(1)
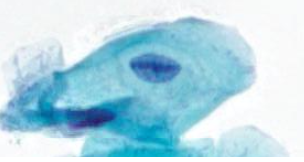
Pap test, light microscopy.
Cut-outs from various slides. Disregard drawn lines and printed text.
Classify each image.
Intermediate squamous cell(s).
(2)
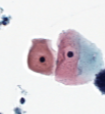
Read as superficial squamous cell(s).
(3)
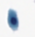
Read as squamous metaplasia.
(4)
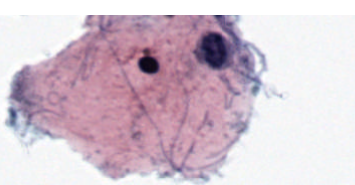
Superficial squamous cell(s).
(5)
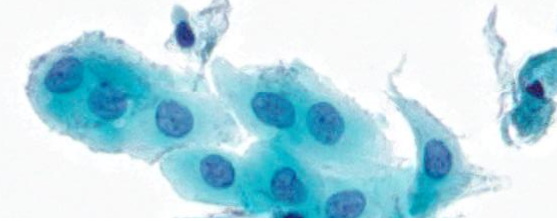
The finding here is squamous metaplasia.
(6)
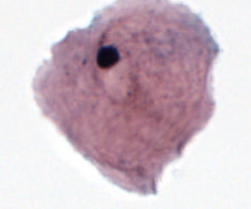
Superficial squamous cell(s). Category: normal cellular component.